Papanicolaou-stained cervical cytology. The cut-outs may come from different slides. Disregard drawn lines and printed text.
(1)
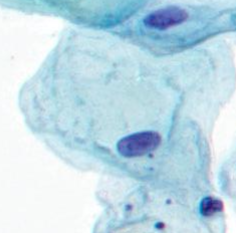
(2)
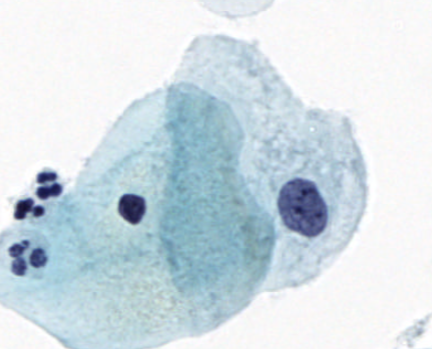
Image 1: intermediate squamous cell(s)
Image 2: ASC-US